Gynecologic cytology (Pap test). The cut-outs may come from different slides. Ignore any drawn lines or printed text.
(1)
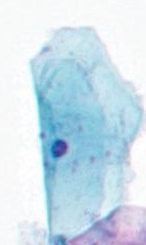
Finding: intermediate squamous cell(s)
Category: normal cellular component
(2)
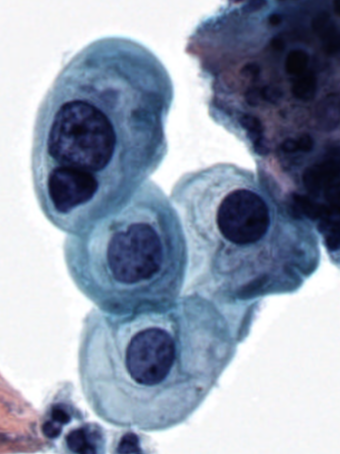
Finding: LSIL
Category: epithelial cell abnormality, squamous
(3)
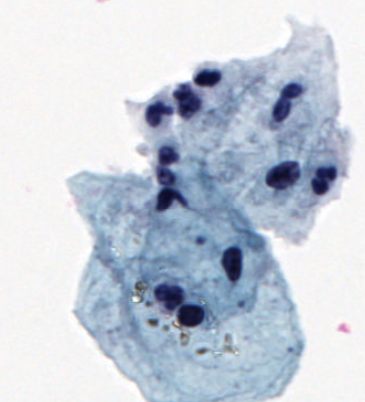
Finding: superficial squamous cell(s)
Category: normal cellular component
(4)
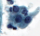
Finding: endocervical cell(s)
Category: normal cellular component
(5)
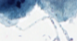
Finding: Candida spp.
Category: organism
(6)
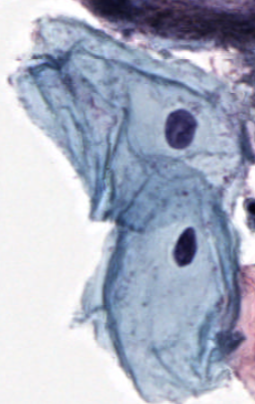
Finding: intermediate squamous cell(s)
Category: normal cellular component
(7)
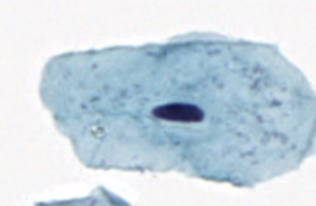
Finding: superficial squamous cell(s)
Category: normal cellular component
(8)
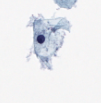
Finding: intermediate squamous cell(s)
Category: normal cellular component